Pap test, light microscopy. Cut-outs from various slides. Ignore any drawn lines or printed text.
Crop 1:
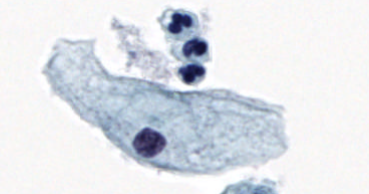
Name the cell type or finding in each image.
This shows superficial squamous cell(s).
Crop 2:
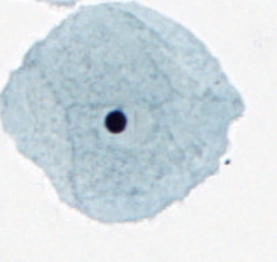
The finding here is superficial squamous cell(s).
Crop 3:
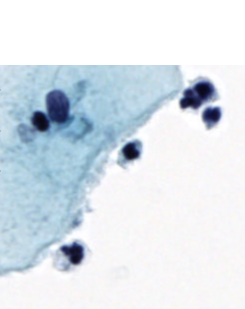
The finding here is intermediate squamous cell(s).
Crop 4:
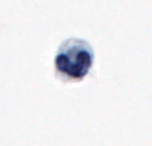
The finding here is polymorphonuclear neutrophil(s).
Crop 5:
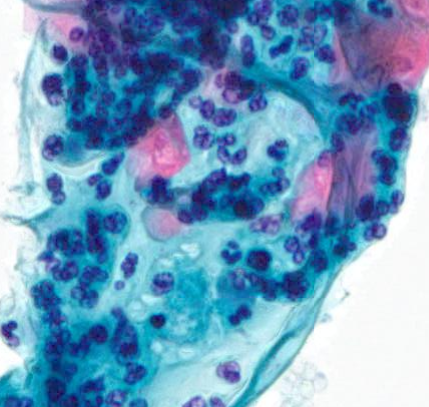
The finding here is polymorphonuclear neutrophil(s).